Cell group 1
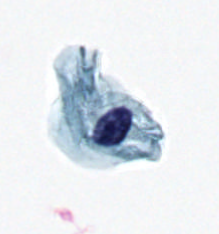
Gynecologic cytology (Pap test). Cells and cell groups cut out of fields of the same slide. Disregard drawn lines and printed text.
Finding: intermediate squamous cell(s)
Category: normal cellular component
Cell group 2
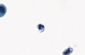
Finding: neutrophil(s)
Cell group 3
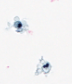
Finding: neutrophil(s)
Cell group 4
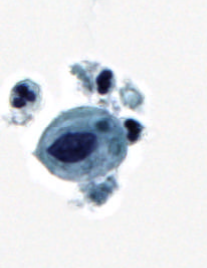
Finding: parabasal cell(s)
Category: normal cellular component
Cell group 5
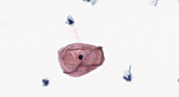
Finding: superficial squamous cell(s)
Category: normal cellular component
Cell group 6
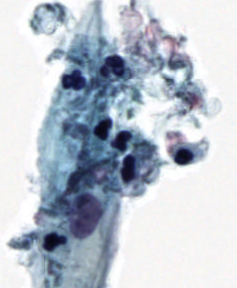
Finding: neutrophil(s)
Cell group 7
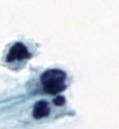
Finding: intermediate squamous cell(s)
Category: normal cellular component
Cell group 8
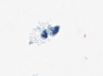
Finding: neutrophil(s)